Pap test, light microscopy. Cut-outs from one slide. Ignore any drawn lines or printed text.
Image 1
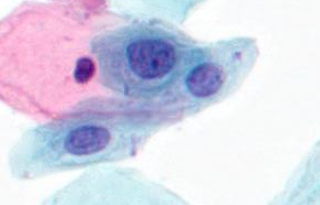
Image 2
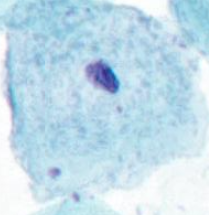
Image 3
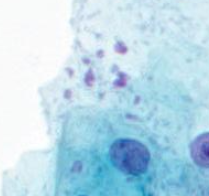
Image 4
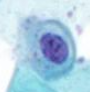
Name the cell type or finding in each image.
Image 1: low-grade squamous intraepithelial lesion (LSIL)
Image 2: Gardnerella vaginalis (shift in flora suggestive of bacterial vaginosis)
Image 3: Gardnerella vaginalis (shift in flora suggestive of bacterial vaginosis)
Image 4: squamous metaplasia